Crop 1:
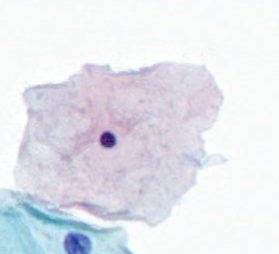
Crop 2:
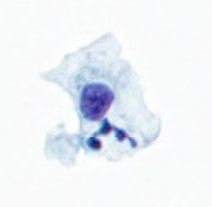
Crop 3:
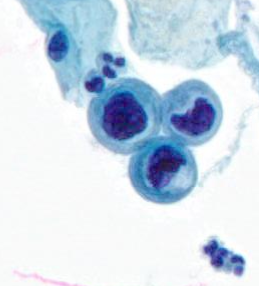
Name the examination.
Gynecologic cytology (Pap test).
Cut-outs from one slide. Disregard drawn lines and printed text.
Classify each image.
Crop 1: superficial squamous cell(s)
Crop 2: low-grade squamous intraepithelial lesion (LSIL)
Crop 3: high-grade squamous intraepithelial lesion (HSIL)